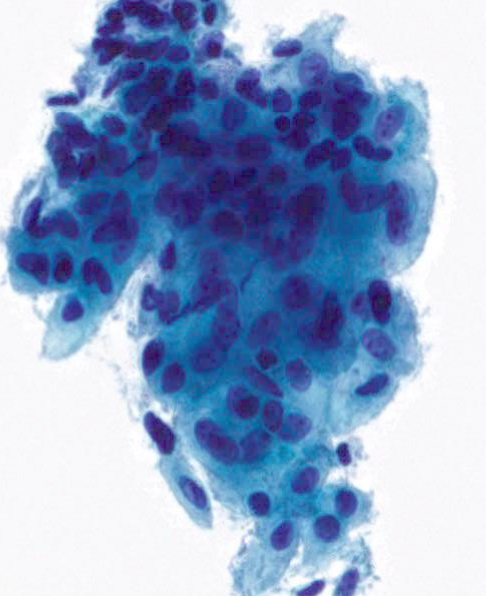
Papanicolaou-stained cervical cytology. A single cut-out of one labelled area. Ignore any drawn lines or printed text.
Interpretation: parabasal cell(s).